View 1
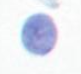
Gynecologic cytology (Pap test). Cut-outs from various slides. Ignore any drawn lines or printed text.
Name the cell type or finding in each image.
Lymphocyte(s).
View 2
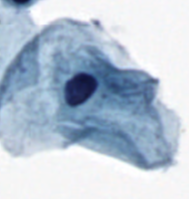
The finding here is superficial squamous cell(s).
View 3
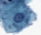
Atypical squamous cells of undetermined significance (ASC-US).